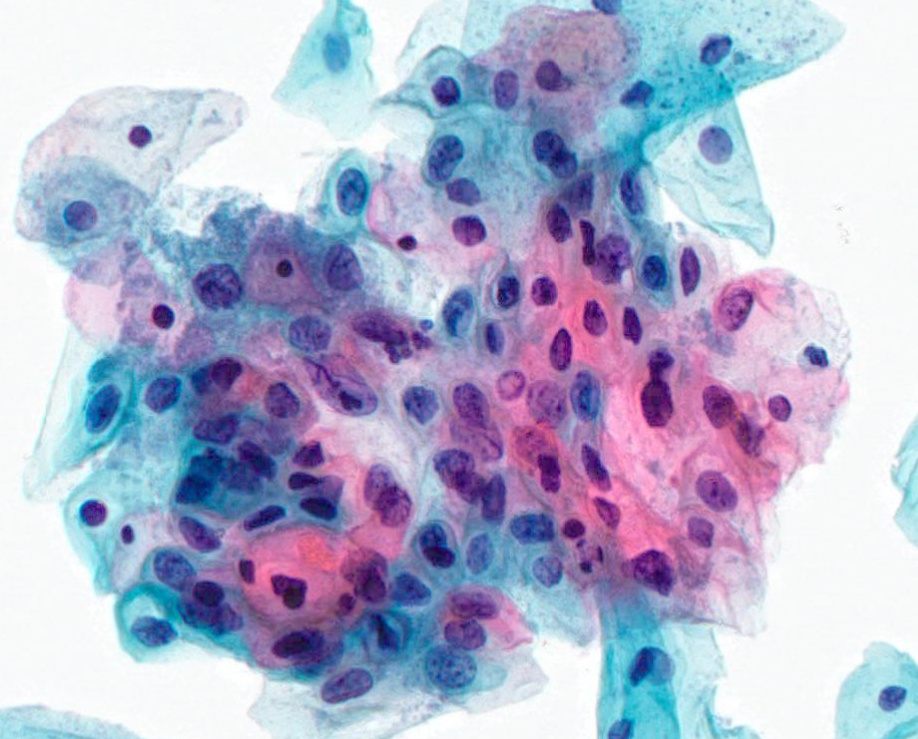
Cervical cytology, Papanicolaou stain.
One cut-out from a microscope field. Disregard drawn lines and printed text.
The finding here is HSIL.